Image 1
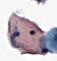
Cervical cytology, Papanicolaou stain.
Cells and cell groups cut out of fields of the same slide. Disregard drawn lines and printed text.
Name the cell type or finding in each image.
Read as superficial squamous cell(s).
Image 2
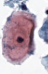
This shows superficial squamous cell(s).
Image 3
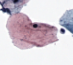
Superficial squamous cell(s). Category: normal cellular component.
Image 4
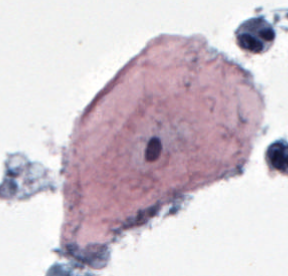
Interpretation: superficial squamous cell(s).
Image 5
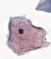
Interpretation: superficial squamous cell(s).
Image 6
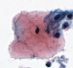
Seen here: superficial squamous cell(s) (category: normal cellular component).
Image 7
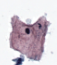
Superficial squamous cell(s).
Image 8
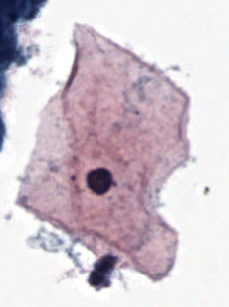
This shows superficial squamous cell(s).